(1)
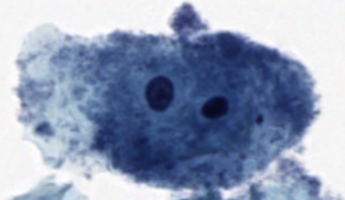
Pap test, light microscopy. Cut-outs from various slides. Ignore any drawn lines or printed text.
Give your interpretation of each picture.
This shows Gardnerella vaginalis.
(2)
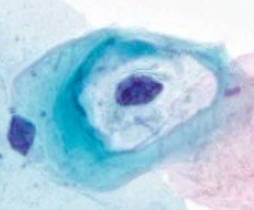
The finding here is low-grade squamous intraepithelial lesion (LSIL).
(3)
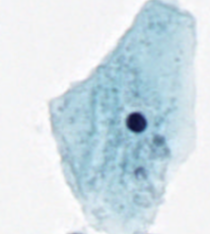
Superficial squamous cell(s).
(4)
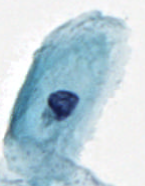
Intermediate squamous cell(s).
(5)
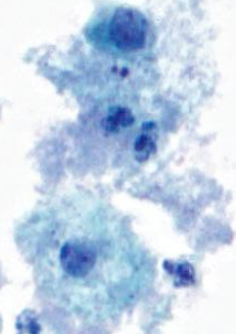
Gardnerella vaginalis. Category: organism.
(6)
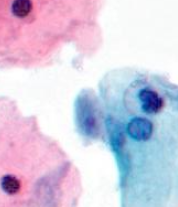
This shows Trichomonas vaginalis.
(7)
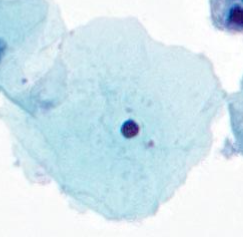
This shows superficial squamous cell(s).
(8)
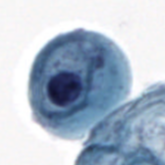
The finding here is squamous metaplasia.